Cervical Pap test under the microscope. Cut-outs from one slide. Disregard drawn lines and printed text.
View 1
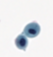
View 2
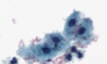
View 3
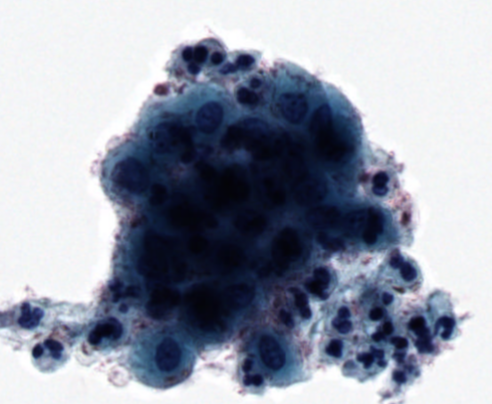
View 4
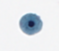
View 1: basal cell(s)
View 2: parabasal cell(s)
View 3: parabasal cell(s)
View 4: parabasal cell(s)